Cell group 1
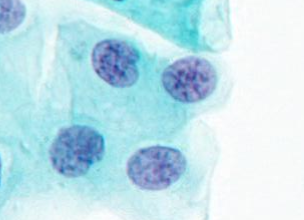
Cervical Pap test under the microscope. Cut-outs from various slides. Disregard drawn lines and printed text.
This shows low-grade squamous intraepithelial lesion (LSIL).
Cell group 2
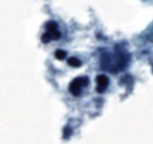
Read as neutrophil(s).
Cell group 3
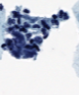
This shows neutrophil(s).
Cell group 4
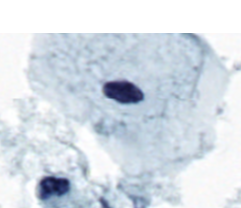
This shows intermediate squamous cell(s).
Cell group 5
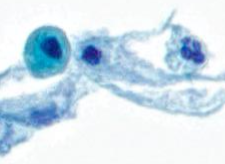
Seen here: parabasal cell(s) (category: normal cellular component).